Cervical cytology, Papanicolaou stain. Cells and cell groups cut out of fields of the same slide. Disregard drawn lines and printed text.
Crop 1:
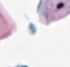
Finding: Trichomonas vaginalis
Category: organism
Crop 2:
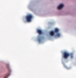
Finding: Trichomonas vaginalis
Category: organism